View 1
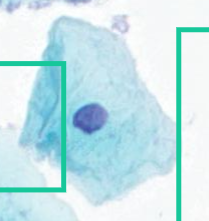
Cervical Pap test under the microscope.
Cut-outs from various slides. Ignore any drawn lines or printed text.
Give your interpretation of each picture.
Read as intermediate squamous cell(s).
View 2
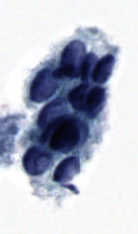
HSIL. Category: epithelial cell abnormality, squamous.
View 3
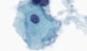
Interpretation: superficial squamous cell(s).
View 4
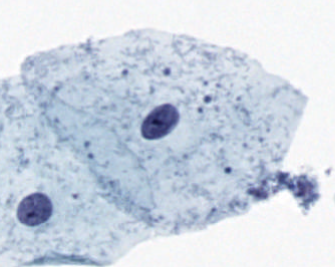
Interpretation: intermediate squamous cell(s).